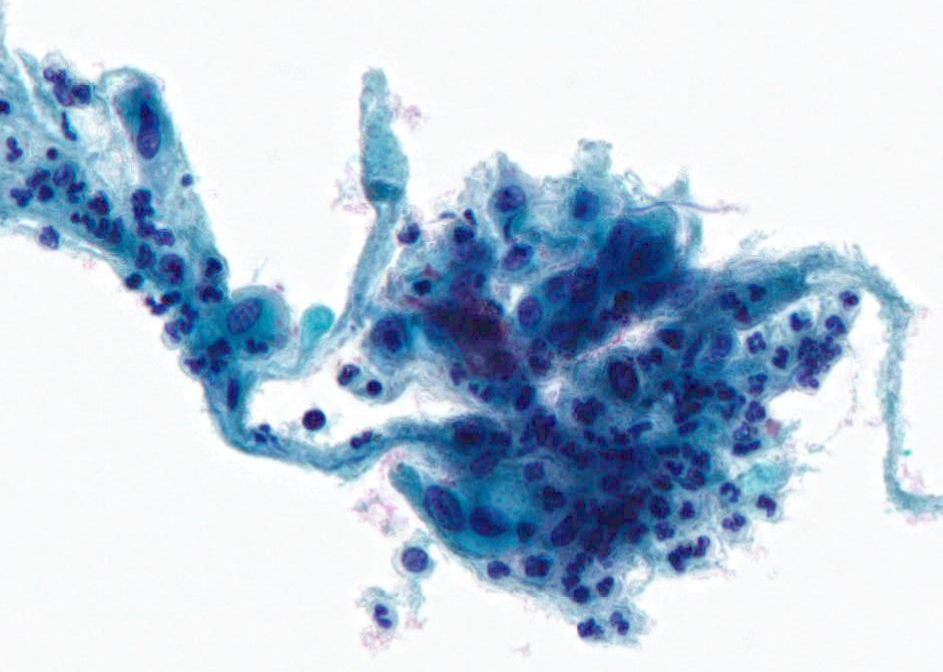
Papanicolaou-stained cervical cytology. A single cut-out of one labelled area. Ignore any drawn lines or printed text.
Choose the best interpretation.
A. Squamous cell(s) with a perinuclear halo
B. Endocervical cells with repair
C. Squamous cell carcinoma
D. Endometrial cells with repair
C. Squamous cell carcinoma